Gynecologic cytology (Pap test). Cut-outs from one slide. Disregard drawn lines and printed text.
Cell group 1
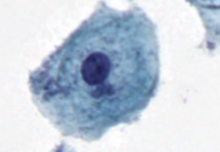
{"finding": "intermediate squamous cell(s)", "category": "normal cellular component"}
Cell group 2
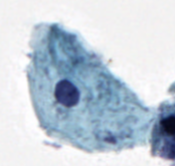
{"finding": "intermediate squamous cell(s)", "category": "normal cellular component"}
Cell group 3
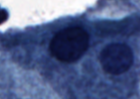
{"finding": "LSIL", "category": "epithelial cell abnormality, squamous"}
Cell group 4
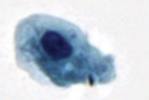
{"finding": "squamous metaplasia", "category": "non-neoplastic finding"}
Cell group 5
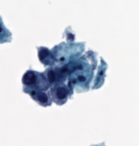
{"finding": "ASC-H", "category": "epithelial cell abnormality, squamous"}
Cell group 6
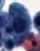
{"finding": "LSIL", "category": "epithelial cell abnormality, squamous"}